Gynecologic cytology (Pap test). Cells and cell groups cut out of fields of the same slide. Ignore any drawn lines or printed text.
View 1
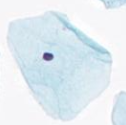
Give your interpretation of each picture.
This shows superficial squamous cell(s).
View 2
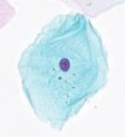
Read as intermediate squamous cell(s).
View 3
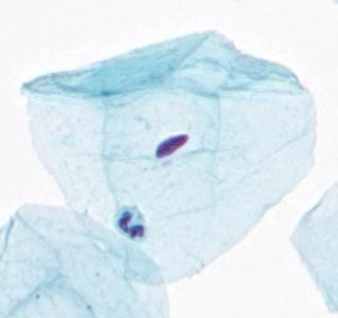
Seen here: superficial squamous cell(s) (category: normal cellular component).